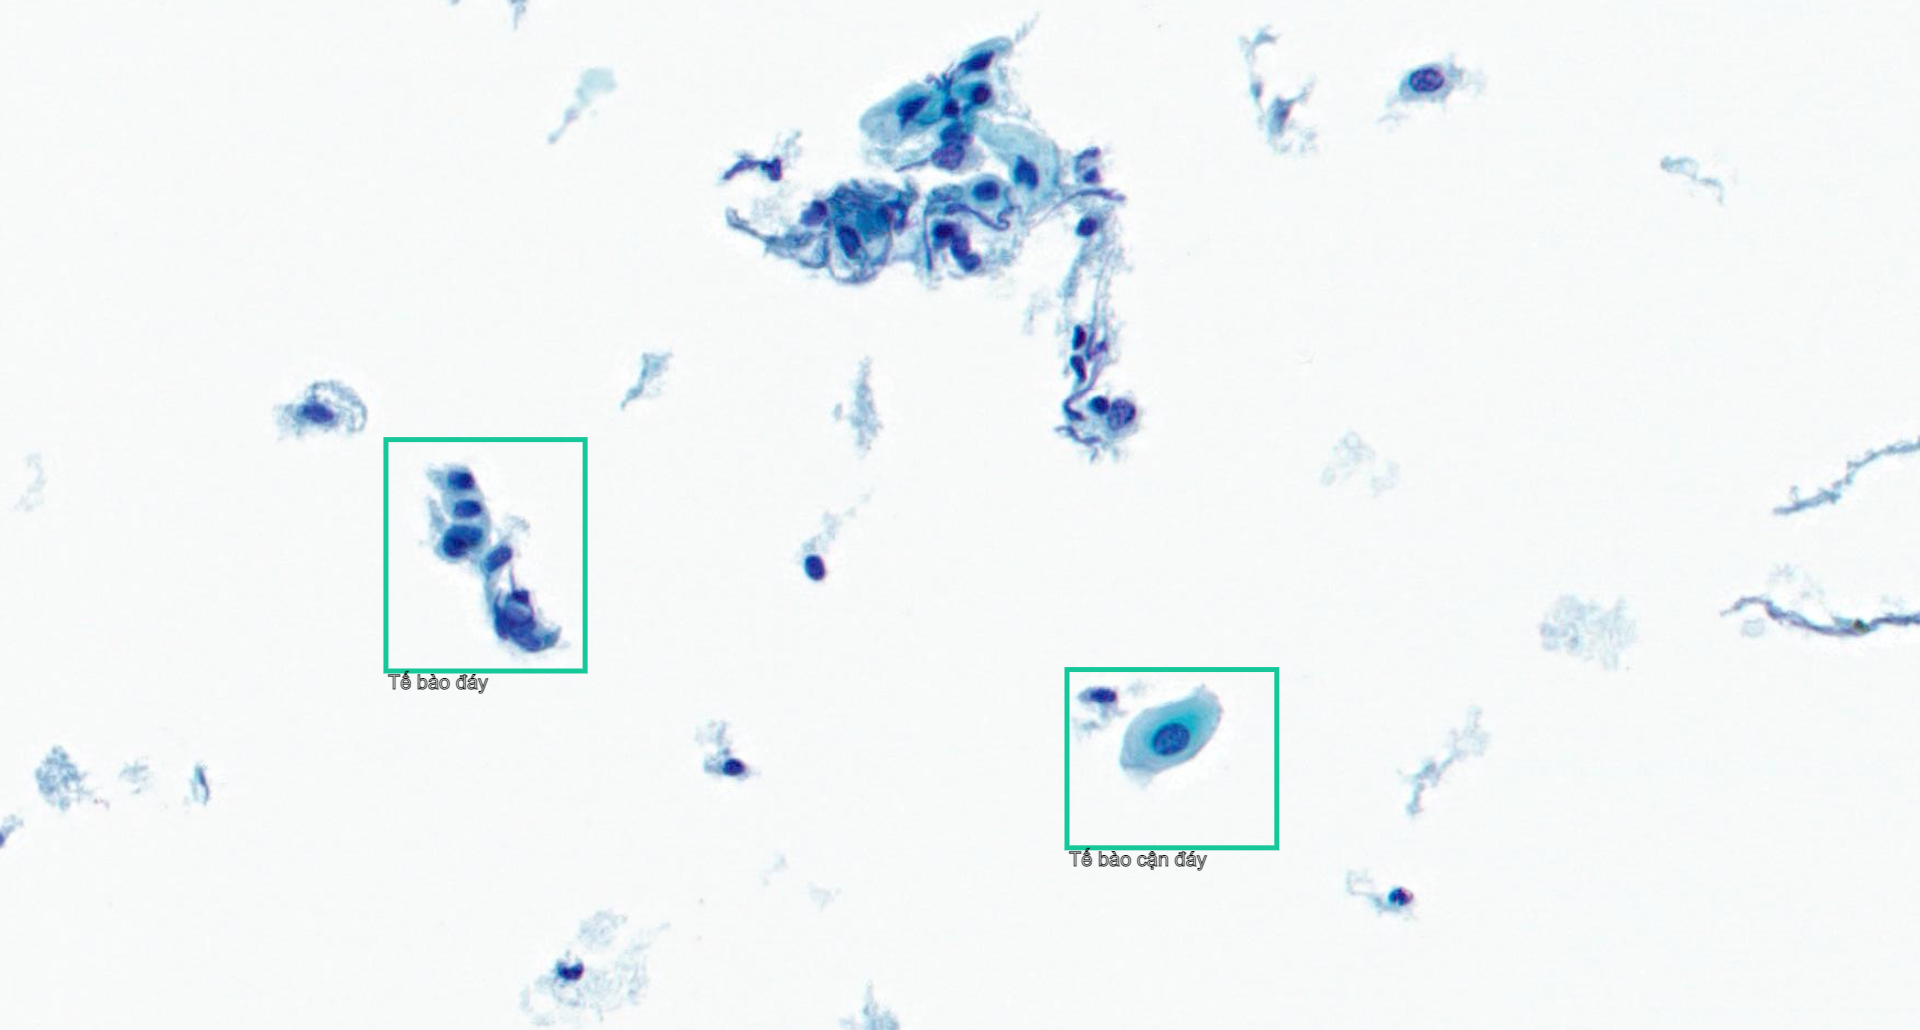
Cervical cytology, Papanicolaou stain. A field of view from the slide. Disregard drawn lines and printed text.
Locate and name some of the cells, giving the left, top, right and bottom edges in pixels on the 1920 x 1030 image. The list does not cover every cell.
Parabasal cell(s) at left=819, top=24, right=1075, bottom=164
Parabasal cell(s) at left=1067, top=670, right=1277, bottom=848